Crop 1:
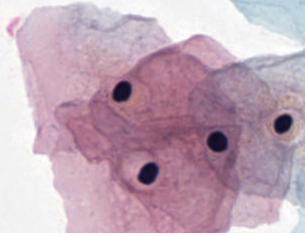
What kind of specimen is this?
Pap test, light microscopy.
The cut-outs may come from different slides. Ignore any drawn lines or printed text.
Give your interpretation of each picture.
The finding here is superficial squamous cell(s).
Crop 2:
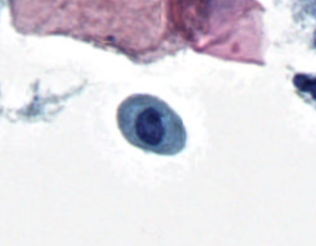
This shows parabasal cell(s).
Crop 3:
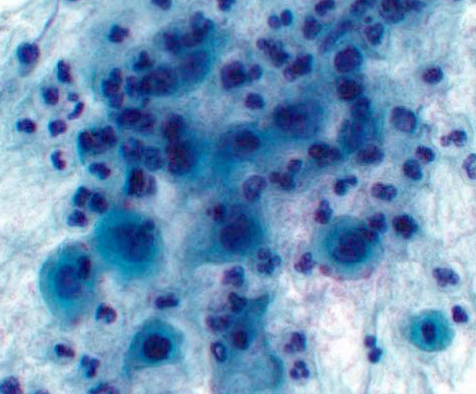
The finding here is ASC-H.
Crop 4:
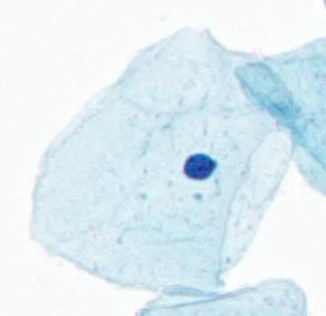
Intermediate squamous cell(s). Category: normal cellular component.
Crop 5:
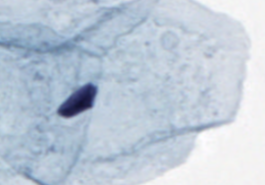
Read as superficial squamous cell(s).
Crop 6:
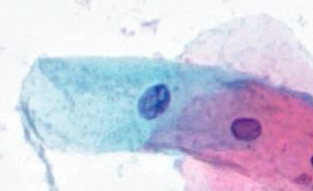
Seen here: intermediate squamous cell(s) (category: normal cellular component).
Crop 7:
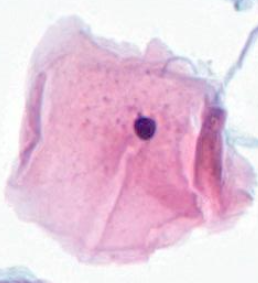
Superficial squamous cell(s). Category: normal cellular component.
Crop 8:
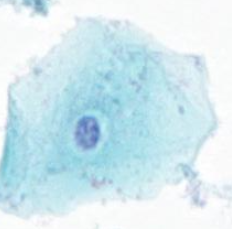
The finding here is intermediate squamous cell(s).